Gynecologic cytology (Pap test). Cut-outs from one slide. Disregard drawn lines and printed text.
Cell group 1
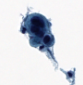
This shows HSIL.
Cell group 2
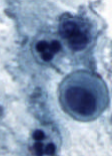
The finding here is parabasal cell(s).
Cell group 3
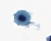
Seen here: parabasal cell(s) (category: normal cellular component).
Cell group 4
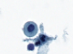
This shows parabasal cell(s).